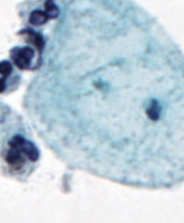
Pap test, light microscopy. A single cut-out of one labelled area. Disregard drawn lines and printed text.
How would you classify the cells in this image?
Seen here: superficial squamous cell(s) (category: normal cellular component).